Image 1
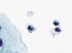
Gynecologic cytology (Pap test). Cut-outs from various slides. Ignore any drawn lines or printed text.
The finding here is neutrophil(s).
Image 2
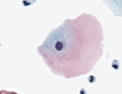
Interpretation: superficial squamous cell(s).
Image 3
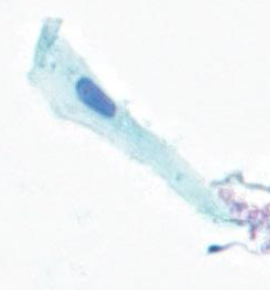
This shows squamous metaplasia.